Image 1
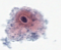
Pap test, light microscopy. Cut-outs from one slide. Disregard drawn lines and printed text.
Finding: shift in flora suggestive of bacterial vaginosis
Category: organism
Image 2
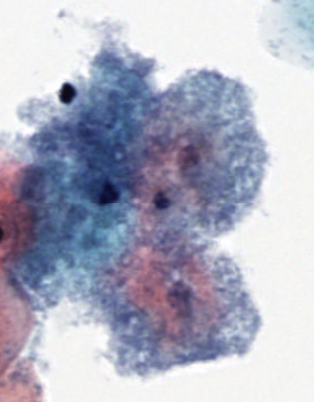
Finding: shift in flora suggestive of bacterial vaginosis
Category: organism
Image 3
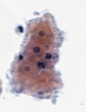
Finding: shift in flora suggestive of bacterial vaginosis
Category: organism
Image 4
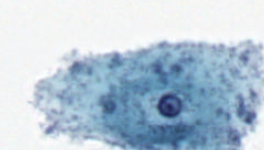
Finding: shift in flora suggestive of bacterial vaginosis
Category: organism
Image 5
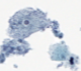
Finding: shift in flora suggestive of bacterial vaginosis
Category: organism
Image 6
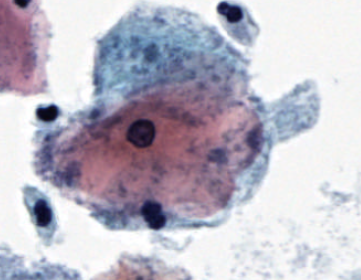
Finding: shift in flora suggestive of bacterial vaginosis
Category: organism